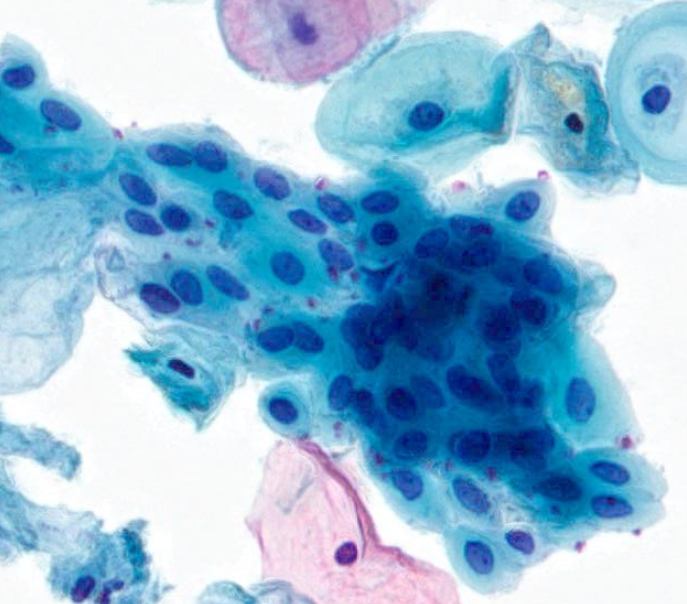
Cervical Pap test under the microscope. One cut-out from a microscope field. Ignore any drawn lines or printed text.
Squamous metaplasia. Category: non-neoplastic finding.